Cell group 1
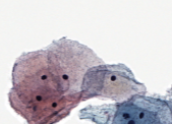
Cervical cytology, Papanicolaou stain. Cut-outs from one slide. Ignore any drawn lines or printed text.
Seen here: superficial squamous cell(s) (category: normal cellular component).
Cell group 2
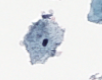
Seen here: superficial squamous cell(s) (category: normal cellular component).
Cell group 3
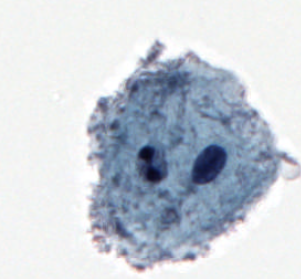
Seen here: intermediate squamous cell(s) (category: normal cellular component).
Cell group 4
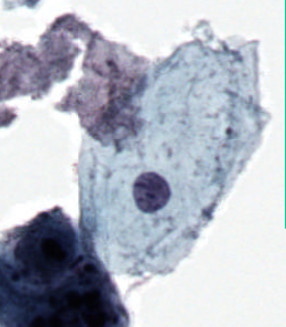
Seen here: intermediate squamous cell(s) (category: normal cellular component).
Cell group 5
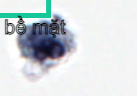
Read as neutrophil(s).
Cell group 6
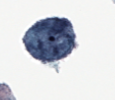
The finding here is shift in flora suggestive of bacterial vaginosis.
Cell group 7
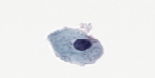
Atypical squamous cells of undetermined significance (ASC-US).
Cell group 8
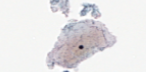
Seen here: superficial squamous cell(s) (category: normal cellular component).